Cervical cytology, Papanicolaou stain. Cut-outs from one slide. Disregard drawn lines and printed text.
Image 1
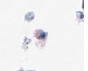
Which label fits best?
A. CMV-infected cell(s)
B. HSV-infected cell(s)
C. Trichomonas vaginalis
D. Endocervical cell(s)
C. Trichomonas vaginalis
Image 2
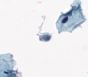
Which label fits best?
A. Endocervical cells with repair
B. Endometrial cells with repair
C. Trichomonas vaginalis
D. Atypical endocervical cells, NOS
C. Trichomonas vaginalis